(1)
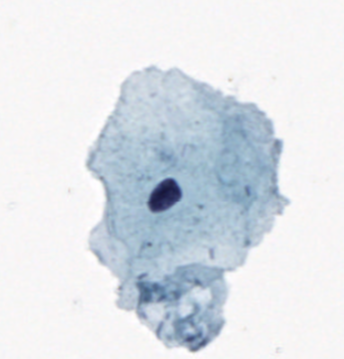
Cervical cytology, Papanicolaou stain.
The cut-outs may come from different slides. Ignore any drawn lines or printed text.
This shows intermediate squamous cell(s).
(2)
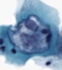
The finding here is low-grade squamous intraepithelial lesion (LSIL).